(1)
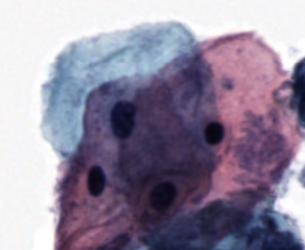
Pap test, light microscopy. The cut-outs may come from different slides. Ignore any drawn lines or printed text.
Finding: superficial squamous cell(s)
Category: normal cellular component
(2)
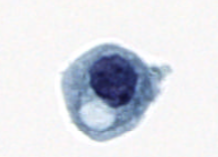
Finding: ASC-H
Category: epithelial cell abnormality, squamous
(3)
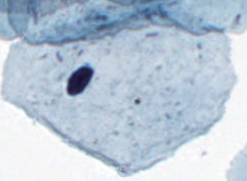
Finding: superficial squamous cell(s)
Category: normal cellular component
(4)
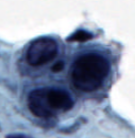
Finding: ASC-H
Category: epithelial cell abnormality, squamous
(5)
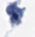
Finding: squamous metaplasia
Category: non-neoplastic finding
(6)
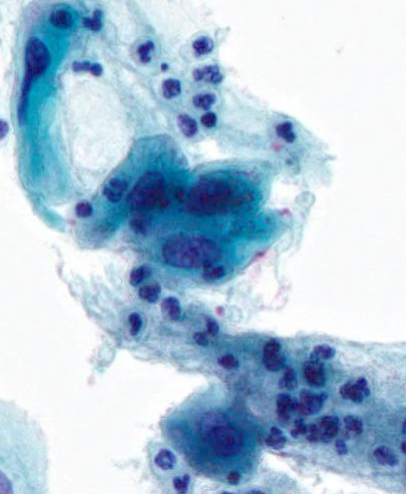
Finding: ASC-H
Category: epithelial cell abnormality, squamous
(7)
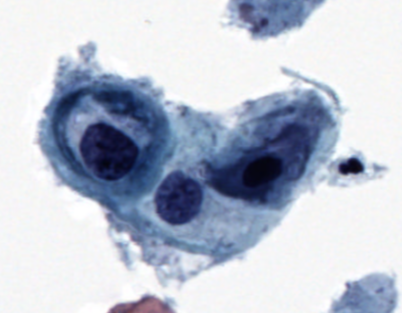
Finding: LSIL
Category: epithelial cell abnormality, squamous
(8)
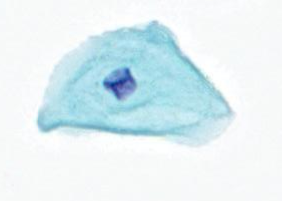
Finding: intermediate squamous cell(s)
Category: normal cellular component